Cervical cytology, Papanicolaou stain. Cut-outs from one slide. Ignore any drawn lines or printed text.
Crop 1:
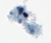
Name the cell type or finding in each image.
Seen here: Trichomonas vaginalis (category: organism).
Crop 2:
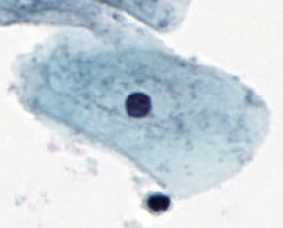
The finding here is superficial squamous cell(s).
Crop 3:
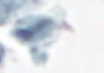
The finding here is Trichomonas vaginalis.
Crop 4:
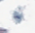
This shows Trichomonas vaginalis.
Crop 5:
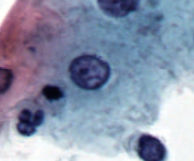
The finding here is intermediate squamous cell(s).